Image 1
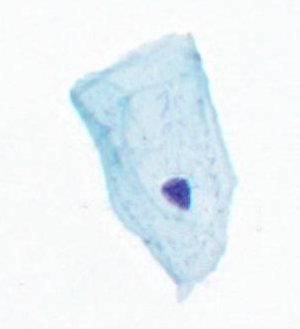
Pap test, light microscopy.
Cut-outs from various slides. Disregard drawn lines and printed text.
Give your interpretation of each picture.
The finding here is intermediate squamous cell(s).
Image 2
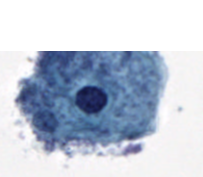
The finding here is intermediate squamous cell(s).
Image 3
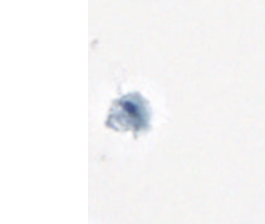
Trichomonas vaginalis. Category: organism.
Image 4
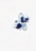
Interpretation: neutrophil(s).
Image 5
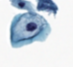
The finding here is LSIL.